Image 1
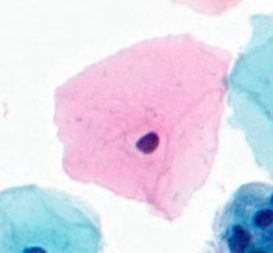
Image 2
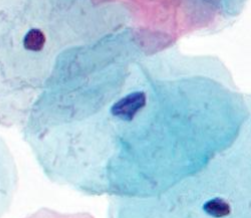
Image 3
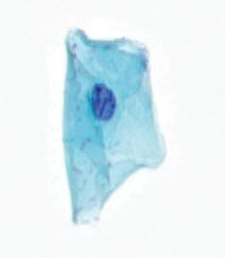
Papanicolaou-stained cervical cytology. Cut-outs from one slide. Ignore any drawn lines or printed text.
Image 1: superficial squamous cell(s)
Image 2: intermediate squamous cell(s)
Image 3: intermediate squamous cell(s)